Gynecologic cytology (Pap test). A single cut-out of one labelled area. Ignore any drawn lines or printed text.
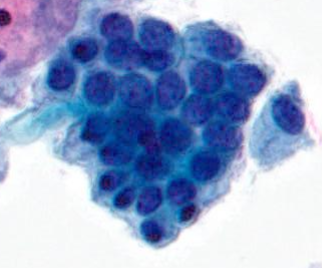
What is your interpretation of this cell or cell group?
This shows endocervical cell(s).